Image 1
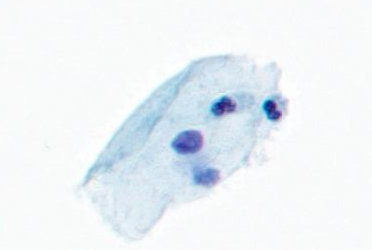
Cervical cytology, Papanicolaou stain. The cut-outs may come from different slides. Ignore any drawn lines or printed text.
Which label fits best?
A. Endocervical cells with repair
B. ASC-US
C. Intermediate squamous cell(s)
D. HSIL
C. Intermediate squamous cell(s)
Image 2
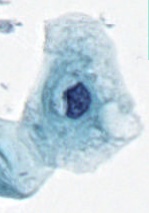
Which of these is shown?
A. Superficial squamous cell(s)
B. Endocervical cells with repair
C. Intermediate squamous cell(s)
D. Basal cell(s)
C. Intermediate squamous cell(s)
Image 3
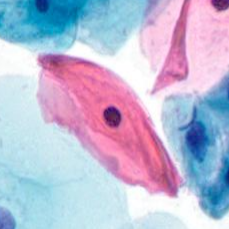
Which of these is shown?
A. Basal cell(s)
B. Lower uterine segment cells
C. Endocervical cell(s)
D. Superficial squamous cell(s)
D. Superficial squamous cell(s)